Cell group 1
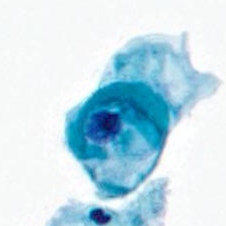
Cervical cytology, Papanicolaou stain.
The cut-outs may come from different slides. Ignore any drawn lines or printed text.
Finding: atypical squamous cells of undetermined significance (ASC-US)
Category: epithelial cell abnormality, squamous
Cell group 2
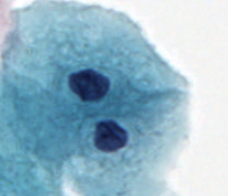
Finding: intermediate squamous cell(s)
Category: normal cellular component
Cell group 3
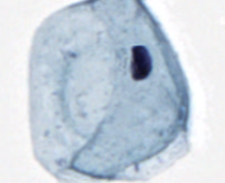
Finding: superficial squamous cell(s)
Category: normal cellular component
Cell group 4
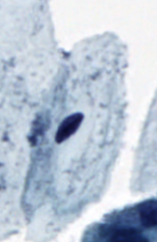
Finding: superficial squamous cell(s)
Category: normal cellular component